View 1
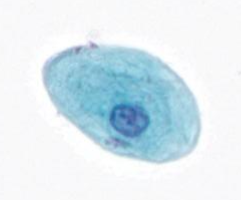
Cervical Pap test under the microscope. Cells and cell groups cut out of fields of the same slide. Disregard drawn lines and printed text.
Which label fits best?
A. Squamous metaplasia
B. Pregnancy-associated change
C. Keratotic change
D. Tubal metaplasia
A. Squamous metaplasia
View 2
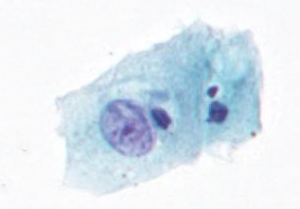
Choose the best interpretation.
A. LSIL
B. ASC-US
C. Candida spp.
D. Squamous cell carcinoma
B. ASC-US
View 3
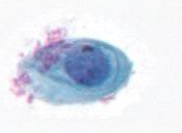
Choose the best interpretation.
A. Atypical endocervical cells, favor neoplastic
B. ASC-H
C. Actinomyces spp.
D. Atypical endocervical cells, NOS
B. ASC-H